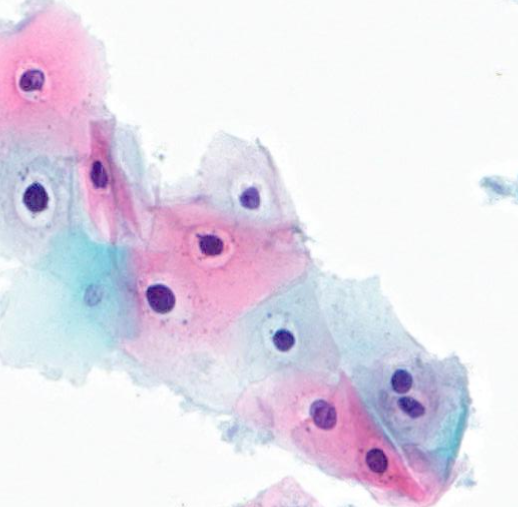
Gynecologic cytology (Pap test).
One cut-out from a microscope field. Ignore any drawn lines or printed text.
This shows Trichomonas vaginalis.